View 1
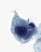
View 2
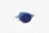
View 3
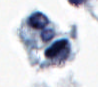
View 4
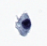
Papanicolaou-stained cervical cytology.
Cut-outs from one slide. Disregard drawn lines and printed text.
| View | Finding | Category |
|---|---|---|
| 1 | LSIL | epithelial cell abnormality, squamous |
| 2 | ASC-H | epithelial cell abnormality, squamous |
| 3 | HSIL | epithelial cell abnormality, squamous |
| 4 | ASC-US | epithelial cell abnormality, squamous |